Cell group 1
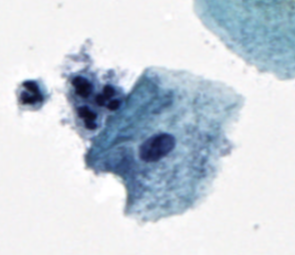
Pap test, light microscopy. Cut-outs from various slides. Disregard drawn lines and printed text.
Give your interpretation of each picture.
This shows intermediate squamous cell(s).
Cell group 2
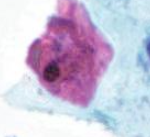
This shows superficial squamous cell(s).
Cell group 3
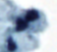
Read as neutrophil(s).
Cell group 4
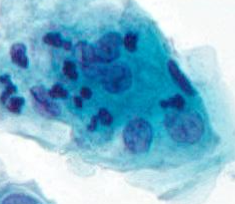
Read as intermediate squamous cell(s).